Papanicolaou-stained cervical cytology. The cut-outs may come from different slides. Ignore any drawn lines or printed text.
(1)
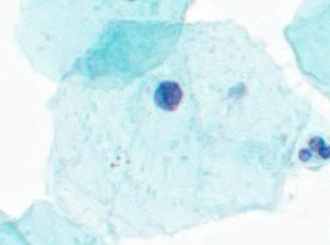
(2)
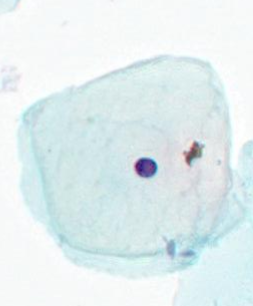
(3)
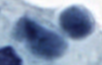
{"image_1": "intermediate squamous cell(s)", "image_2": "superficial squamous cell(s)", "image_3": "Trichomonas vaginalis"}